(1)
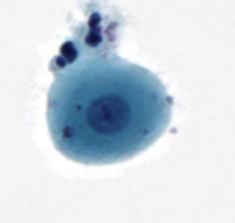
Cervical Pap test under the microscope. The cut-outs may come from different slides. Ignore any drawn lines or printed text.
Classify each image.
Seen here: squamous metaplasia (category: non-neoplastic finding).
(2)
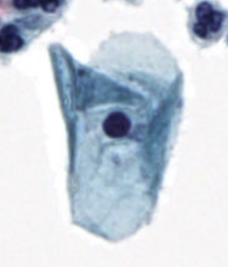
Seen here: superficial squamous cell(s) (category: normal cellular component).
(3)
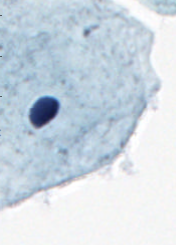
Seen here: superficial squamous cell(s) (category: normal cellular component).
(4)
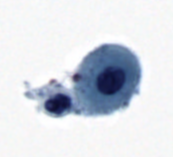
This shows squamous metaplasia.
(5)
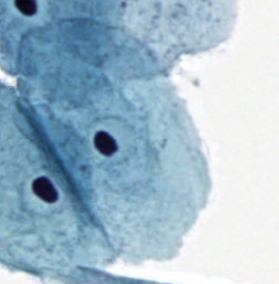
Interpretation: superficial squamous cell(s).